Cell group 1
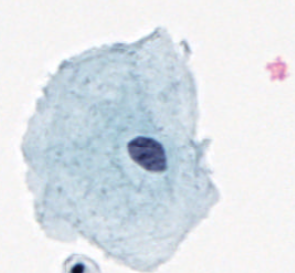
Gynecologic cytology (Pap test).
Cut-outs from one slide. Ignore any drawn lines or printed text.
Interpretation: intermediate squamous cell(s).
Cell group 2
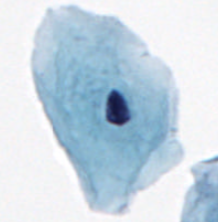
Seen here: intermediate squamous cell(s) (category: normal cellular component).
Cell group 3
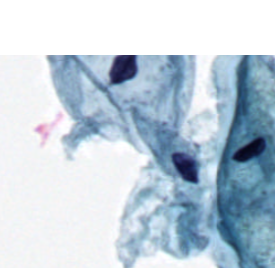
Superficial squamous cell(s). Category: normal cellular component.